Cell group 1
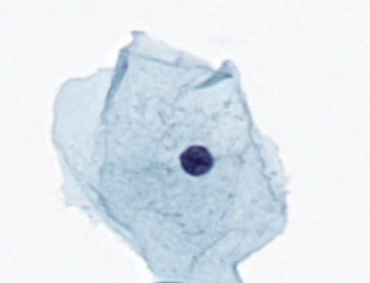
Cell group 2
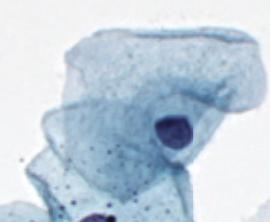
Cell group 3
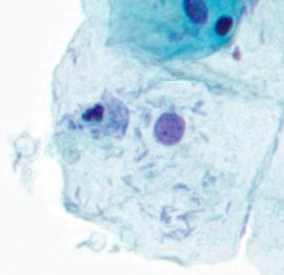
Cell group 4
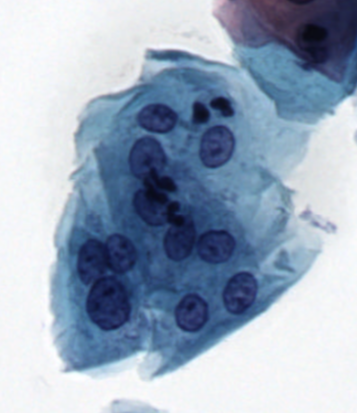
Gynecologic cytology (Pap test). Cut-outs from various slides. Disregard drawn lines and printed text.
Cell group 1: intermediate squamous cell(s)
Cell group 2: intermediate squamous cell(s)
Cell group 3: intermediate squamous cell(s)
Cell group 4: intermediate squamous cell(s)